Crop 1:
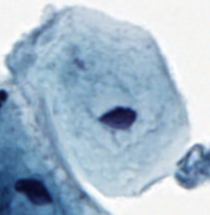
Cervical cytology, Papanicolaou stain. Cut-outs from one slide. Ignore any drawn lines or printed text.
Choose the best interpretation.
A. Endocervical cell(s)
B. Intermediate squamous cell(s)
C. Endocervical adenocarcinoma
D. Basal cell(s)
B. Intermediate squamous cell(s)
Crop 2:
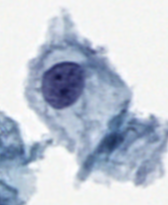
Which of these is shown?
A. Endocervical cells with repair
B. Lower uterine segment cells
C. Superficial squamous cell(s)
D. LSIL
D. LSIL
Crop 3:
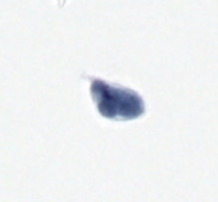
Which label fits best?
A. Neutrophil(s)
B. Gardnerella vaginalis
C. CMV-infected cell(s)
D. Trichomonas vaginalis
D. Trichomonas vaginalis